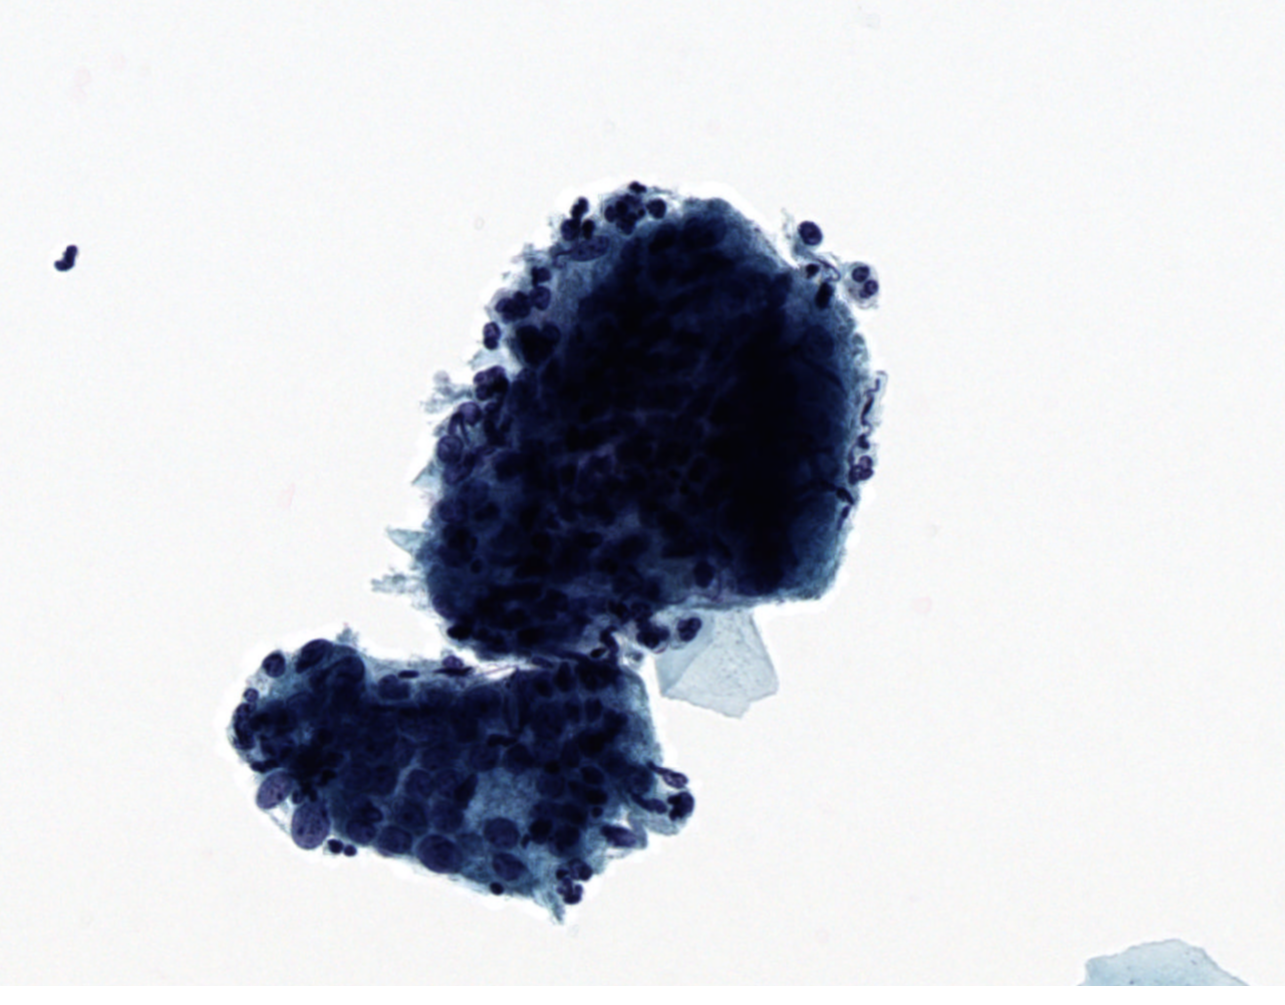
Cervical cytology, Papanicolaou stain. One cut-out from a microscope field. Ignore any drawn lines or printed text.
Finding: endocervical glandular cell(s)
Category: normal cellular component